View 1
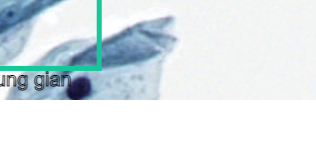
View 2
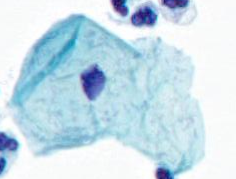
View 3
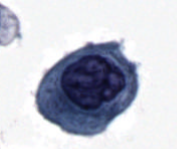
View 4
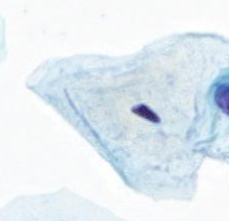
Pap test, light microscopy.
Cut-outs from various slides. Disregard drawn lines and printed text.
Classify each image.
View 1: superficial squamous cell(s)
View 2: intermediate squamous cell(s)
View 3: ASC-H
View 4: superficial squamous cell(s)